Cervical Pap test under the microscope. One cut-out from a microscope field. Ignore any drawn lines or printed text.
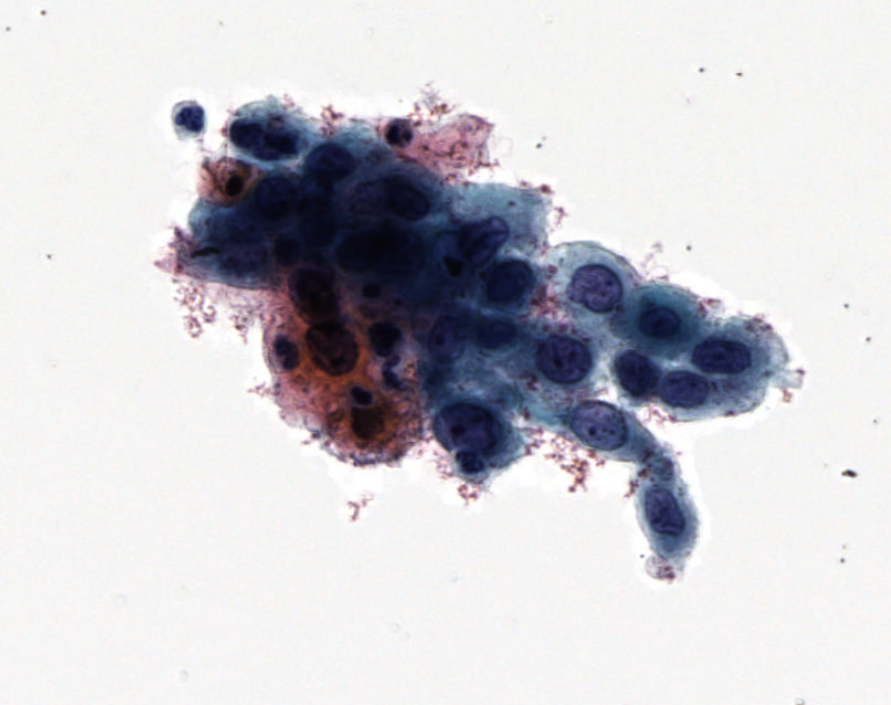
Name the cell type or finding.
HSIL.